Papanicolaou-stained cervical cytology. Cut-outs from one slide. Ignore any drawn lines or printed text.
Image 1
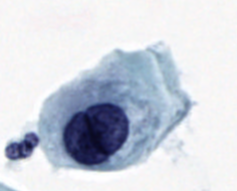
This shows low-grade squamous intraepithelial lesion (LSIL).
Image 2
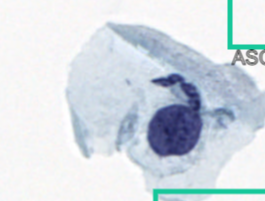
This shows low-grade squamous intraepithelial lesion (LSIL).
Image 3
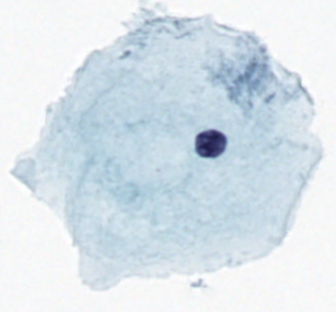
The finding here is intermediate squamous cell(s).
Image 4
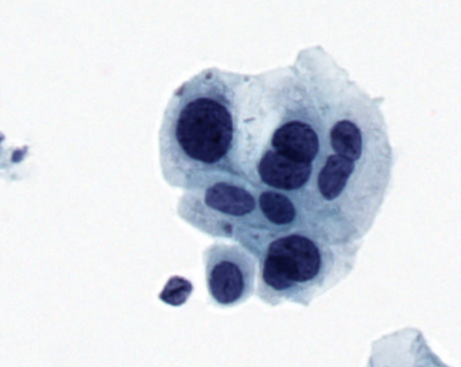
Read as ASC-H.
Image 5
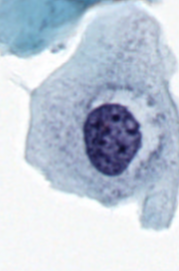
Low-grade squamous intraepithelial lesion (LSIL).
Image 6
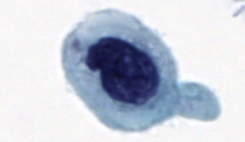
This shows ASC-H.
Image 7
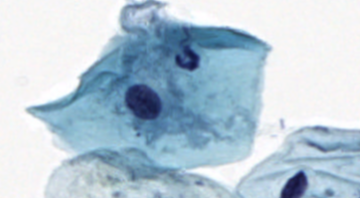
Seen here: intermediate squamous cell(s) (category: normal cellular component).
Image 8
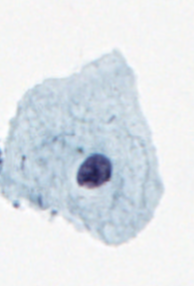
Interpretation: intermediate squamous cell(s).